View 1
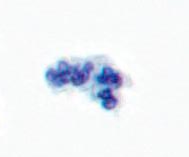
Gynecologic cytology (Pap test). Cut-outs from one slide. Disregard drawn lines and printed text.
Interpretation: polymorphonuclear neutrophil(s).
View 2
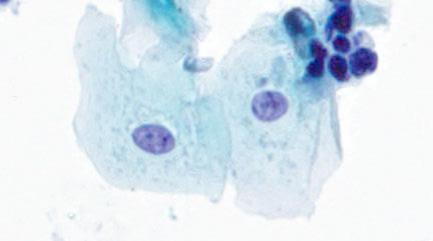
Intermediate squamous cell(s). Category: normal cellular component.
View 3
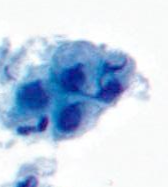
Squamous metaplasia. Category: non-neoplastic finding.
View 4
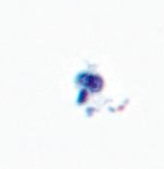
Interpretation: polymorphonuclear neutrophil(s).
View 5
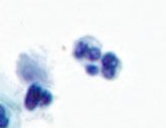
Interpretation: polymorphonuclear neutrophil(s).
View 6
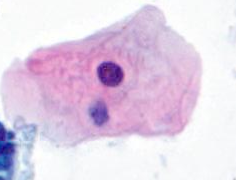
This shows superficial squamous cell(s).